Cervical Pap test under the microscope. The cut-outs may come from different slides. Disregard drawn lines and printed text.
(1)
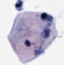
Read as superficial squamous cell(s).
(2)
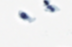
Interpretation: endocervical glandular cell(s).
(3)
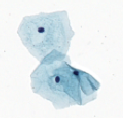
Superficial squamous cell(s).
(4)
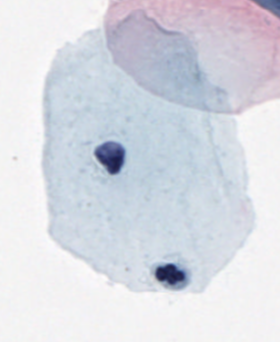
Intermediate squamous cell(s).